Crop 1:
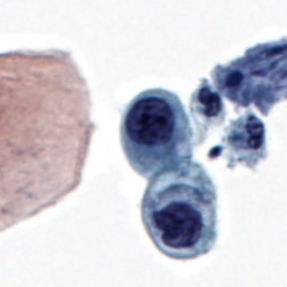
Papanicolaou-stained cervical cytology.
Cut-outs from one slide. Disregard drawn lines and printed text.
Finding: ASC-H
Category: epithelial cell abnormality, squamous
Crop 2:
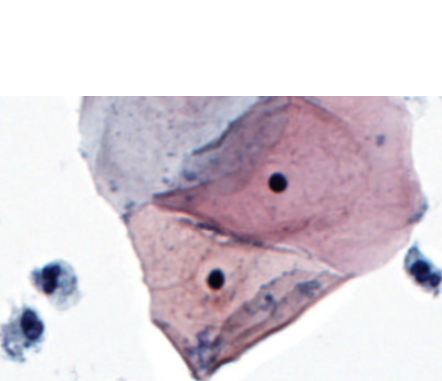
Finding: superficial squamous cell(s)
Category: normal cellular component
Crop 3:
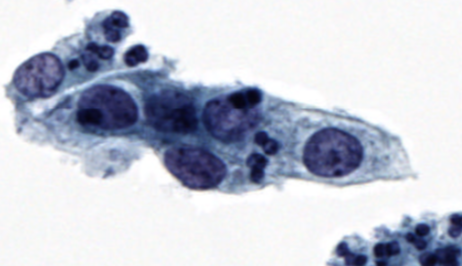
Finding: high-grade squamous intraepithelial lesion (HSIL)
Category: epithelial cell abnormality, squamous
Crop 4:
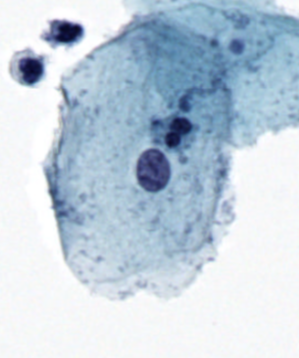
Finding: intermediate squamous cell(s)
Category: normal cellular component
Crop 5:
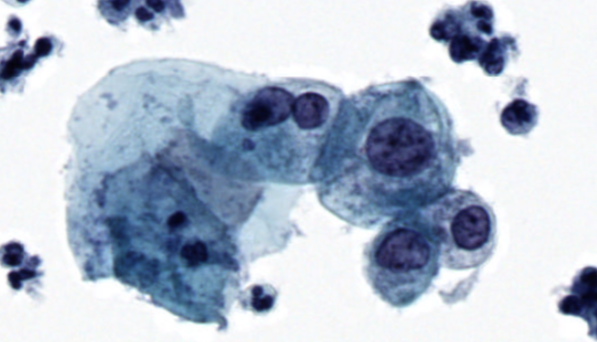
Finding: ASC-H
Category: epithelial cell abnormality, squamous
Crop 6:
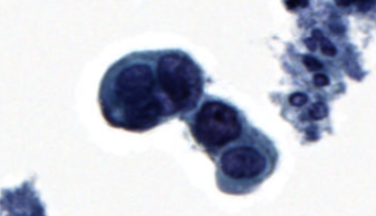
Finding: high-grade squamous intraepithelial lesion (HSIL)
Category: epithelial cell abnormality, squamous